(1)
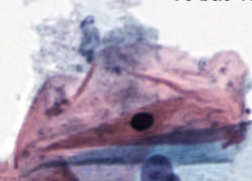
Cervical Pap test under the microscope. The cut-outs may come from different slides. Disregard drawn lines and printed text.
Interpretation: superficial squamous cell(s).
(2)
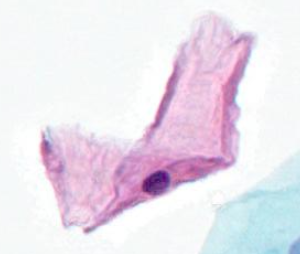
Read as superficial squamous cell(s).
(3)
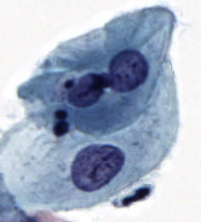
Seen here: low-grade squamous intraepithelial lesion (LSIL) (category: epithelial cell abnormality, squamous).
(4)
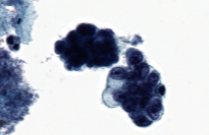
Atypical glandular cells, favor neoplastic (AGC-FN). Category: epithelial cell abnormality, glandular.
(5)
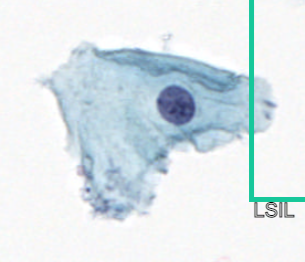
This shows intermediate squamous cell(s).
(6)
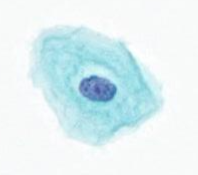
Read as intermediate squamous cell(s).
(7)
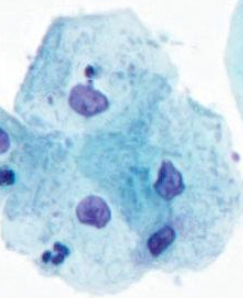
Seen here: shift in flora suggestive of bacterial vaginosis (category: organism).
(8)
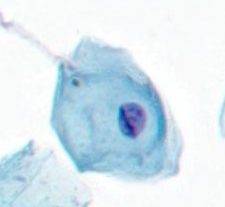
Interpretation: intermediate squamous cell(s).